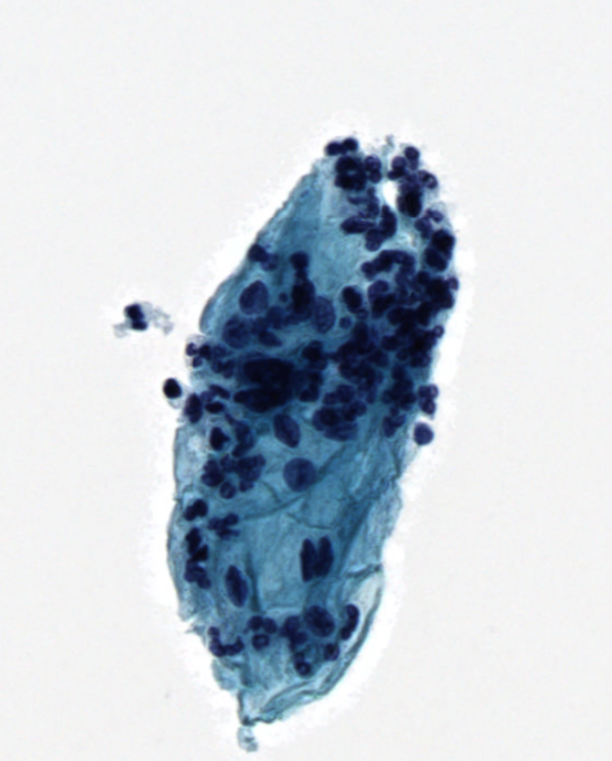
Gynecologic cytology (Pap test).
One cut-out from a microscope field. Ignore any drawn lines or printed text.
Interpretation: intermediate squamous cell(s).